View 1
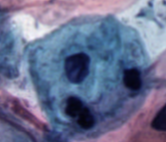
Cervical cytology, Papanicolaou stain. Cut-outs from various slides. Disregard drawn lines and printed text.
This shows ASC-US.
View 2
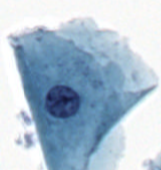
Intermediate squamous cell(s). Category: normal cellular component.
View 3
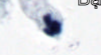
Interpretation: polymorphonuclear neutrophil(s).
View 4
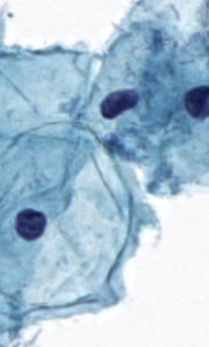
The finding here is intermediate squamous cell(s).